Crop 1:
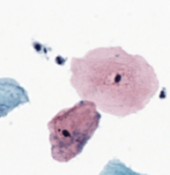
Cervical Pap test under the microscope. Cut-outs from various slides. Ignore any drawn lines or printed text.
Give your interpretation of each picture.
Interpretation: superficial squamous cell(s).
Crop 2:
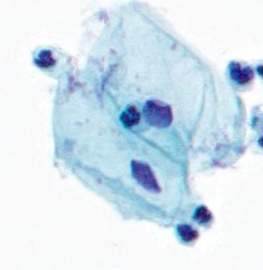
Intermediate squamous cell(s).
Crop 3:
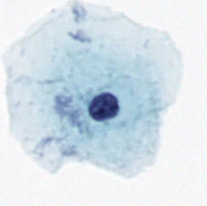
This shows intermediate squamous cell(s).